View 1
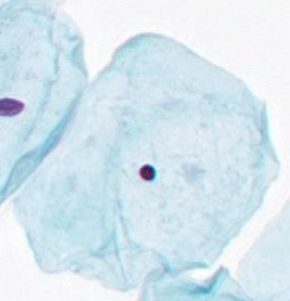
Cervical Pap test under the microscope.
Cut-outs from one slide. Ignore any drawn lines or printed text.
This shows superficial squamous cell(s).
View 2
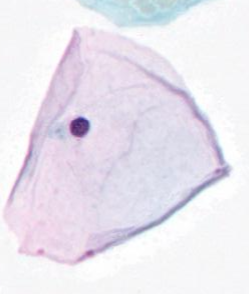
Superficial squamous cell(s). Category: normal cellular component.
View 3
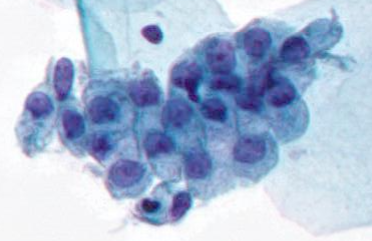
Endocervical cell(s).
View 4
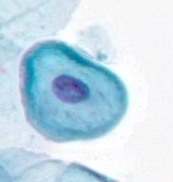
Interpretation: atypical squamous cells of undetermined significance (ASC-US).
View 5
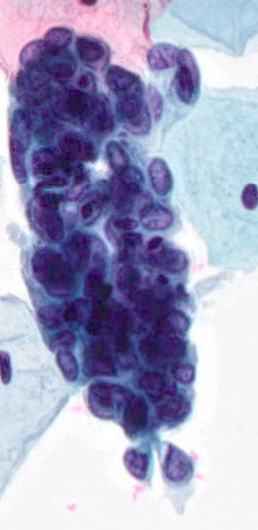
Endometrial cells.